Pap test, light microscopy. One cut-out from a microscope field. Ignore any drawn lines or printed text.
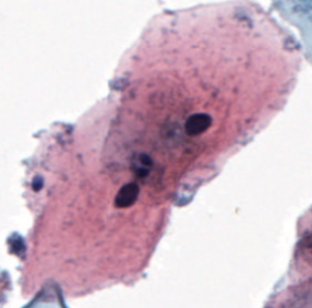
Finding: superficial squamous cell(s)
Category: normal cellular component